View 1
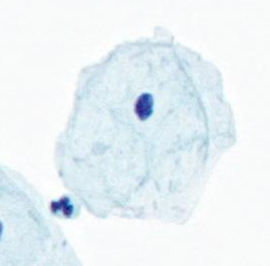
Cervical Pap test under the microscope.
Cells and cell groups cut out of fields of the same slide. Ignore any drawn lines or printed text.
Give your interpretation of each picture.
This shows superficial squamous cell(s).
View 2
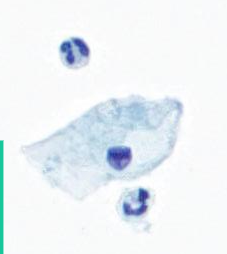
This shows intermediate squamous cell(s).
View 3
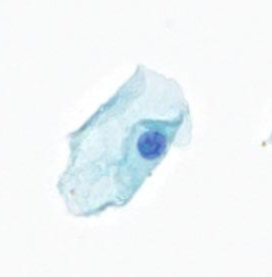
Intermediate squamous cell(s).